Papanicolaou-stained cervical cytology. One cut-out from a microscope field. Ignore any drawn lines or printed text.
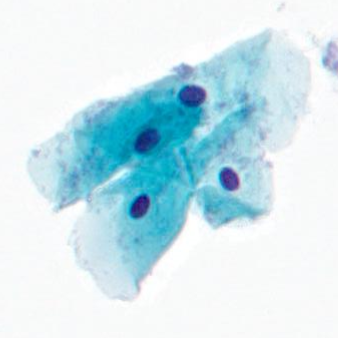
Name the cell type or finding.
Interpretation: intermediate squamous cell(s).